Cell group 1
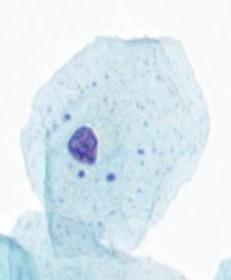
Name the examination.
Gynecologic cytology (Pap test).
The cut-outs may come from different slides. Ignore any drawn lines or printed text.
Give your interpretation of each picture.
Seen here: intermediate squamous cell(s) (category: normal cellular component).
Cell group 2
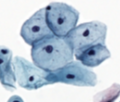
Intermediate squamous cell(s).
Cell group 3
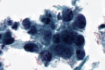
HSIL. Category: epithelial cell abnormality, squamous.
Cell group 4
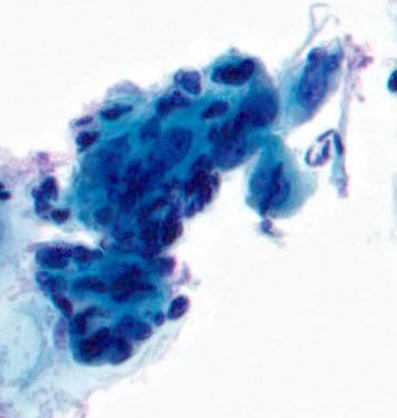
Read as atypical squamous cells, cannot exclude HSIL (ASC-H).
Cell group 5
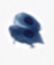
Squamous metaplasia. Category: non-neoplastic finding.